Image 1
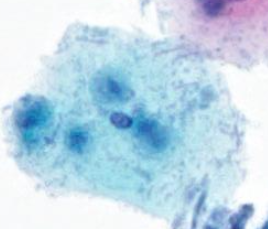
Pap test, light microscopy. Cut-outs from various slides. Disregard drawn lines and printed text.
Finding: Trichomonas vaginalis
Category: organism
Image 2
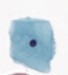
Finding: intermediate squamous cell(s)
Category: normal cellular component
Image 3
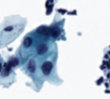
Finding: atypical squamous cells, cannot exclude HSIL (ASC-H)
Category: epithelial cell abnormality, squamous
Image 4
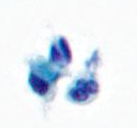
Finding: polymorphonuclear neutrophil(s)
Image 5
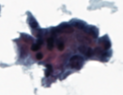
Finding: endocervical cell(s)
Category: normal cellular component
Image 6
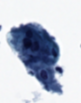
Finding: shift in flora suggestive of bacterial vaginosis
Category: organism